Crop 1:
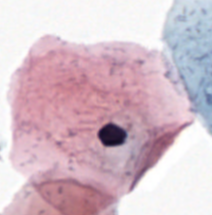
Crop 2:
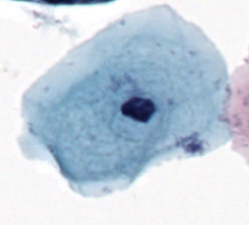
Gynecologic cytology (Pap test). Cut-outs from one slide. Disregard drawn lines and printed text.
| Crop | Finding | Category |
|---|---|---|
| 1 | superficial squamous cell(s) | normal cellular component |
| 2 | superficial squamous cell(s) | normal cellular component |